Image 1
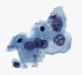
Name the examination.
Cervical Pap test under the microscope.
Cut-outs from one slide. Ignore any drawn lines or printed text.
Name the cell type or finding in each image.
This shows atypical squamous cells, cannot exclude HSIL (ASC-H).
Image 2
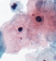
This shows superficial squamous cell(s).
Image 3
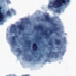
Shift in flora suggestive of bacterial vaginosis. Category: organism.